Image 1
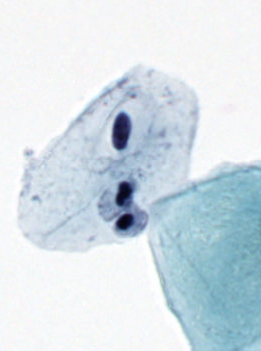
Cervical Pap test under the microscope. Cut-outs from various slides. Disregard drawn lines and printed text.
Finding: intermediate squamous cell(s)
Category: normal cellular component
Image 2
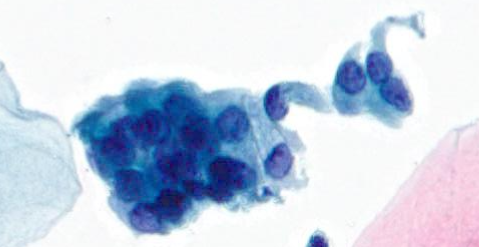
Finding: endocervical cell(s)
Category: normal cellular component
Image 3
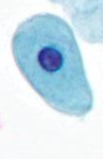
Finding: parabasal cell(s)
Category: normal cellular component
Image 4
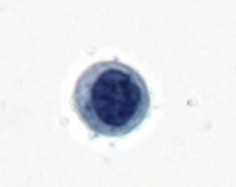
Finding: high-grade squamous intraepithelial lesion (HSIL)
Category: epithelial cell abnormality, squamous
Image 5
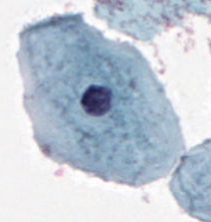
Finding: intermediate squamous cell(s)
Category: normal cellular component
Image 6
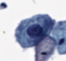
Finding: LSIL
Category: epithelial cell abnormality, squamous